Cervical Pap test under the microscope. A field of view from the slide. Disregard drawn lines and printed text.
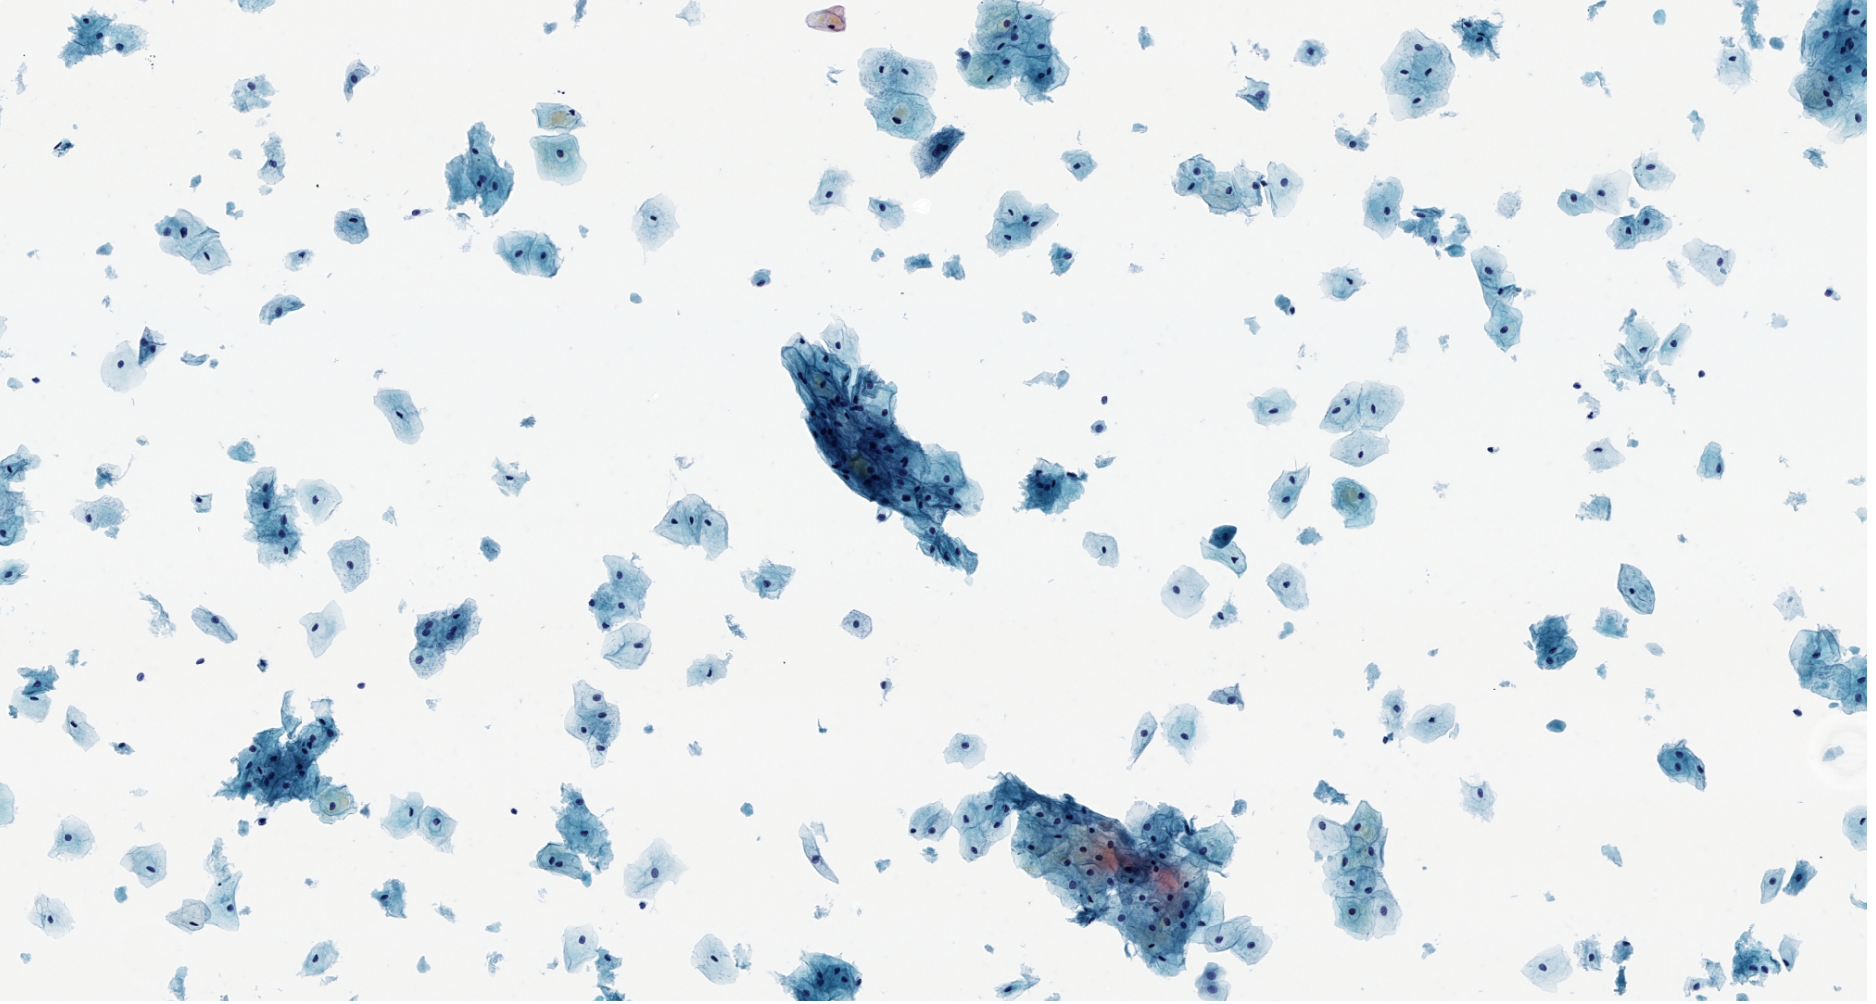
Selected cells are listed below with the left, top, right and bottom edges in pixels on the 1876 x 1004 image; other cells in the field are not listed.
1. Superficial squamous cell(s): left=640, top=475, right=743, bottom=573
2. Superficial squamous cell(s): left=789, top=2, right=871, bottom=42
3. Superficial squamous cell(s): left=1276, top=798, right=1446, bottom=954